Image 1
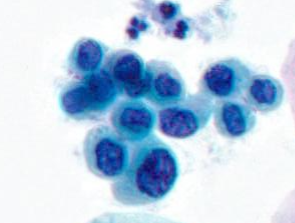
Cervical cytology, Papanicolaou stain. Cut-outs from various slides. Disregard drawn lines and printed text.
Finding: HSIL
Category: epithelial cell abnormality, squamous
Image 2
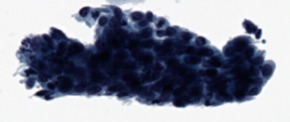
Finding: endocervical cell(s)
Category: normal cellular component
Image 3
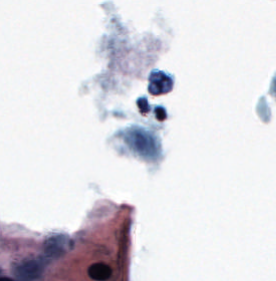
Finding: Trichomonas vaginalis
Category: organism